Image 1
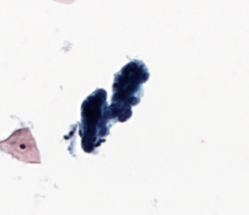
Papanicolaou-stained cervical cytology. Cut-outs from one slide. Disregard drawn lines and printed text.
Read as endocervical cells with repair.
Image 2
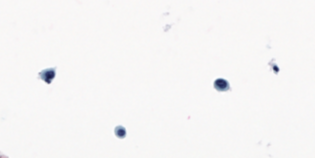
Seen here: ASC-H (category: epithelial cell abnormality, squamous).
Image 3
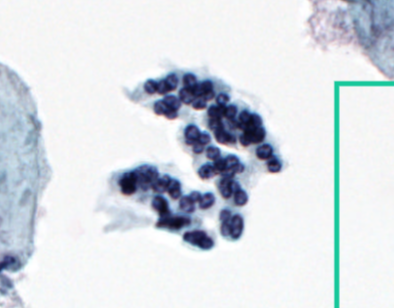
This shows neutrophil(s).